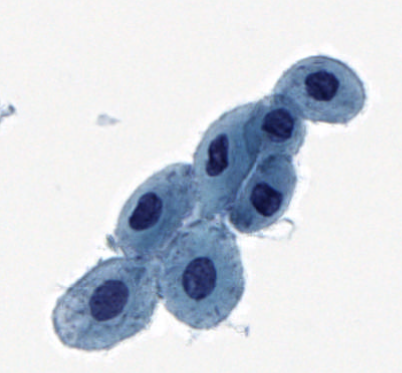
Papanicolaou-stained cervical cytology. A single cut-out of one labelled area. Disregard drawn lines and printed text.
Finding: squamous metaplasia
Category: non-neoplastic finding